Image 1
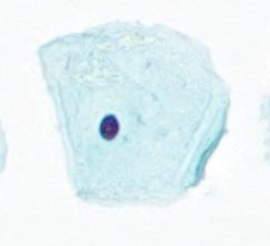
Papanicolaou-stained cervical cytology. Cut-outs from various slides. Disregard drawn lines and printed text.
Read as superficial squamous cell(s).
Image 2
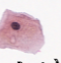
Interpretation: superficial squamous cell(s).
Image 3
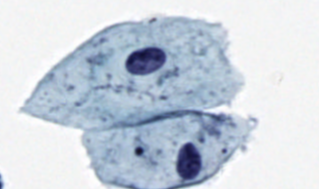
Intermediate squamous cell(s). Category: normal cellular component.
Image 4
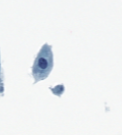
This shows squamous metaplasia.